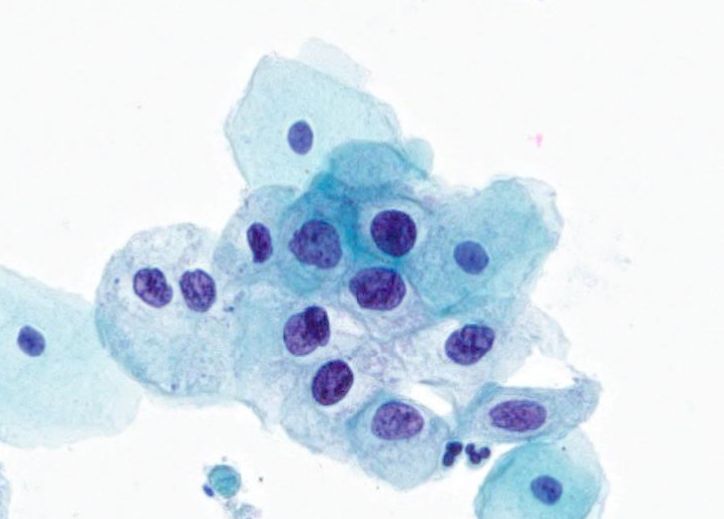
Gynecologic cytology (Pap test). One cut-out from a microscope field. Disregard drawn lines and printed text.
{"finding": "LSIL", "category": "epithelial cell abnormality, squamous"}